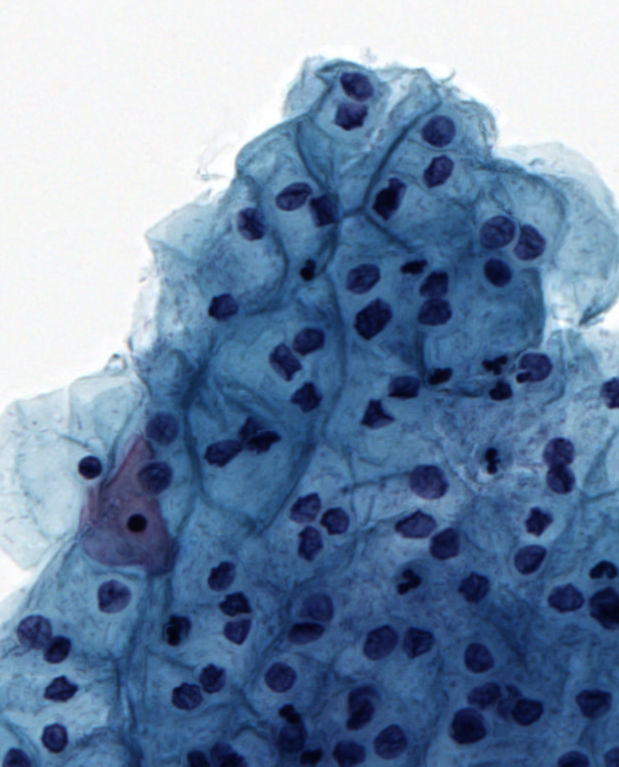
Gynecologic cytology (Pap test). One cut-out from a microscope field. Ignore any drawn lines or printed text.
Intermediate squamous cell(s).